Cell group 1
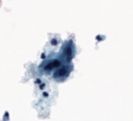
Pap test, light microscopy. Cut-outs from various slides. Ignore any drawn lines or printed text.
The finding here is parabasal cell(s).
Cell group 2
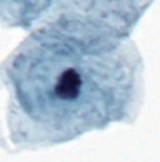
Interpretation: intermediate squamous cell(s).
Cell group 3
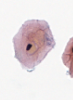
Interpretation: superficial squamous cell(s).
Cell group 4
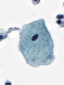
Read as intermediate squamous cell(s).
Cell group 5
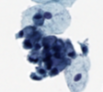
Seen here: endocervical cell(s) (category: normal cellular component).